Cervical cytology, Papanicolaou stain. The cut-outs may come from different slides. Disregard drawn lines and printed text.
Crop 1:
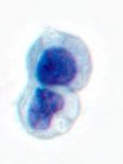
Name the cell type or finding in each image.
The finding here is HSIL.
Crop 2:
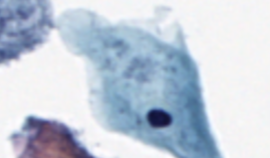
The finding here is superficial squamous cell(s).
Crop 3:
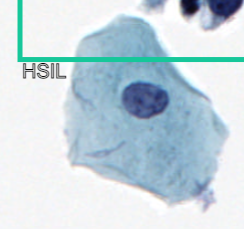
Seen here: intermediate squamous cell(s) (category: normal cellular component).